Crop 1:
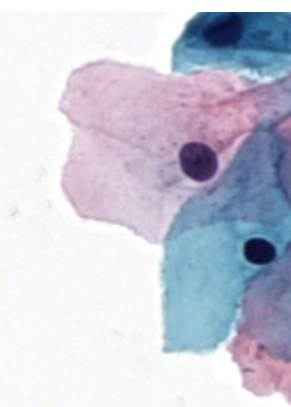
Gynecologic cytology (Pap test).
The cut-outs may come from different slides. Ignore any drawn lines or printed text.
The finding here is superficial squamous cell(s).
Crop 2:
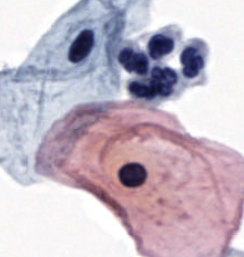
Interpretation: superficial squamous cell(s).
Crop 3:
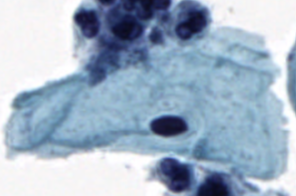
This shows superficial squamous cell(s).